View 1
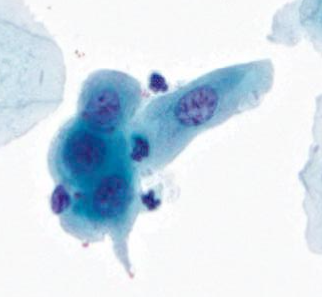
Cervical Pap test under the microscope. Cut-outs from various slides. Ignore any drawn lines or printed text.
Read as squamous metaplasia.
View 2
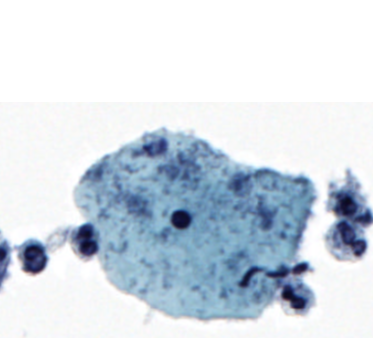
Read as Gardnerella vaginalis.
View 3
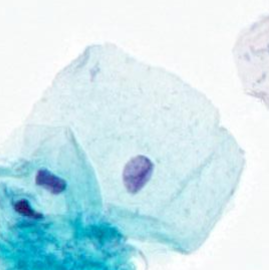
The finding here is intermediate squamous cell(s).
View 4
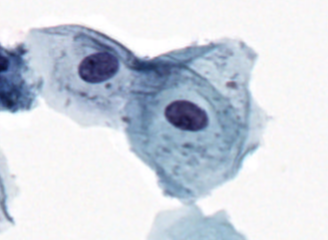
Interpretation: atypical squamous cells of undetermined significance (ASC-US).
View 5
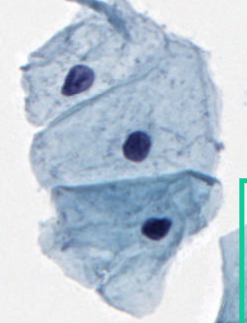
Seen here: intermediate squamous cell(s) (category: normal cellular component).